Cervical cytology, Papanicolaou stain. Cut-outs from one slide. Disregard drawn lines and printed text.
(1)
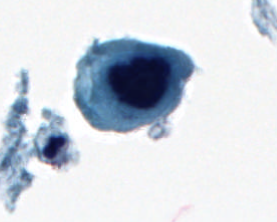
{"finding": "HSIL", "category": "epithelial cell abnormality, squamous"}
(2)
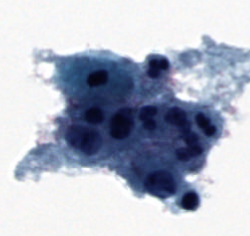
{"finding": "parabasal cell(s)", "category": "normal cellular component"}
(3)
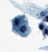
{"finding": "parabasal cell(s)", "category": "normal cellular component"}
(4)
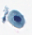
{"finding": "parabasal cell(s)", "category": "normal cellular component"}
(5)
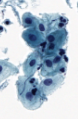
{"finding": "parabasal cell(s)", "category": "normal cellular component"}